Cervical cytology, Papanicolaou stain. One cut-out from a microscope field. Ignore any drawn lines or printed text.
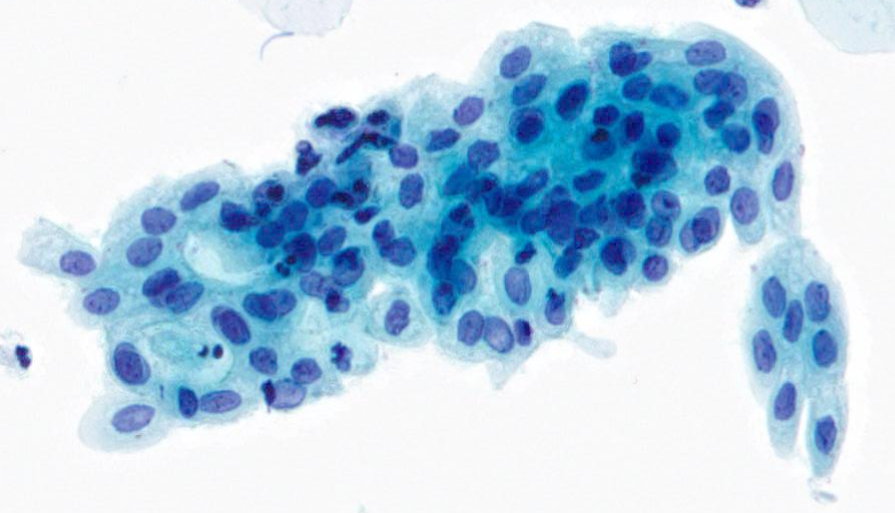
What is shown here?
Squamous metaplasia. Category: non-neoplastic finding.